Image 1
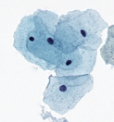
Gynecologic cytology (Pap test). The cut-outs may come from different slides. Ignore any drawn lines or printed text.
Seen here: superficial squamous cell(s) (category: normal cellular component).
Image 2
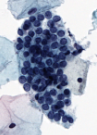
Read as endocervical glandular cell(s).
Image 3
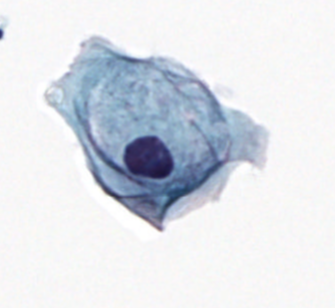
This shows ASC-US.